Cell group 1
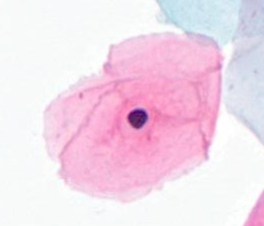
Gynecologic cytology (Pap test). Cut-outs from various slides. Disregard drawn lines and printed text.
Finding: superficial squamous cell(s)
Category: normal cellular component
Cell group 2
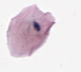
Finding: superficial squamous cell(s)
Category: normal cellular component
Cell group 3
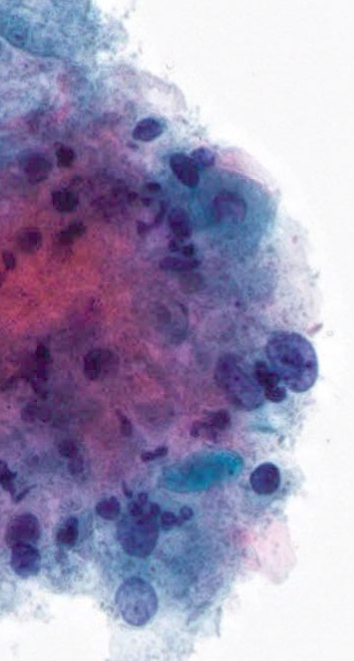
Finding: squamous cell carcinoma
Category: epithelial cell abnormality, squamous
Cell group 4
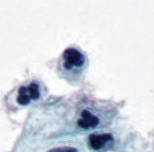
Finding: polymorphonuclear neutrophil(s)